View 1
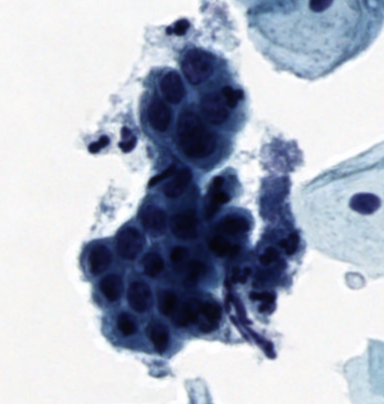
Pap test, light microscopy.
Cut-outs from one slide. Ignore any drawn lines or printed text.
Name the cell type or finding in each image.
ASC-H. Category: epithelial cell abnormality, squamous.
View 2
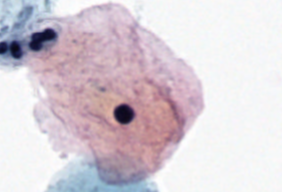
Seen here: superficial squamous cell(s) (category: normal cellular component).
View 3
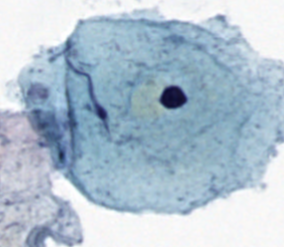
Seen here: superficial squamous cell(s) (category: normal cellular component).
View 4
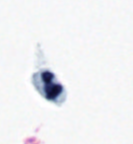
Read as neutrophil(s).
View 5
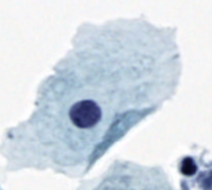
Intermediate squamous cell(s).
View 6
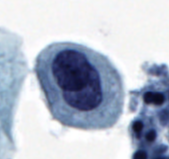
Interpretation: parabasal cell(s).
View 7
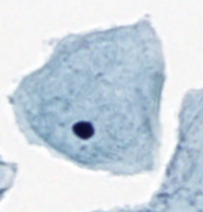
Seen here: superficial squamous cell(s) (category: normal cellular component).
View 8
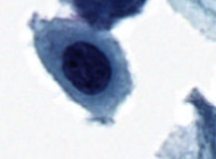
Seen here: squamous metaplasia (category: non-neoplastic finding).